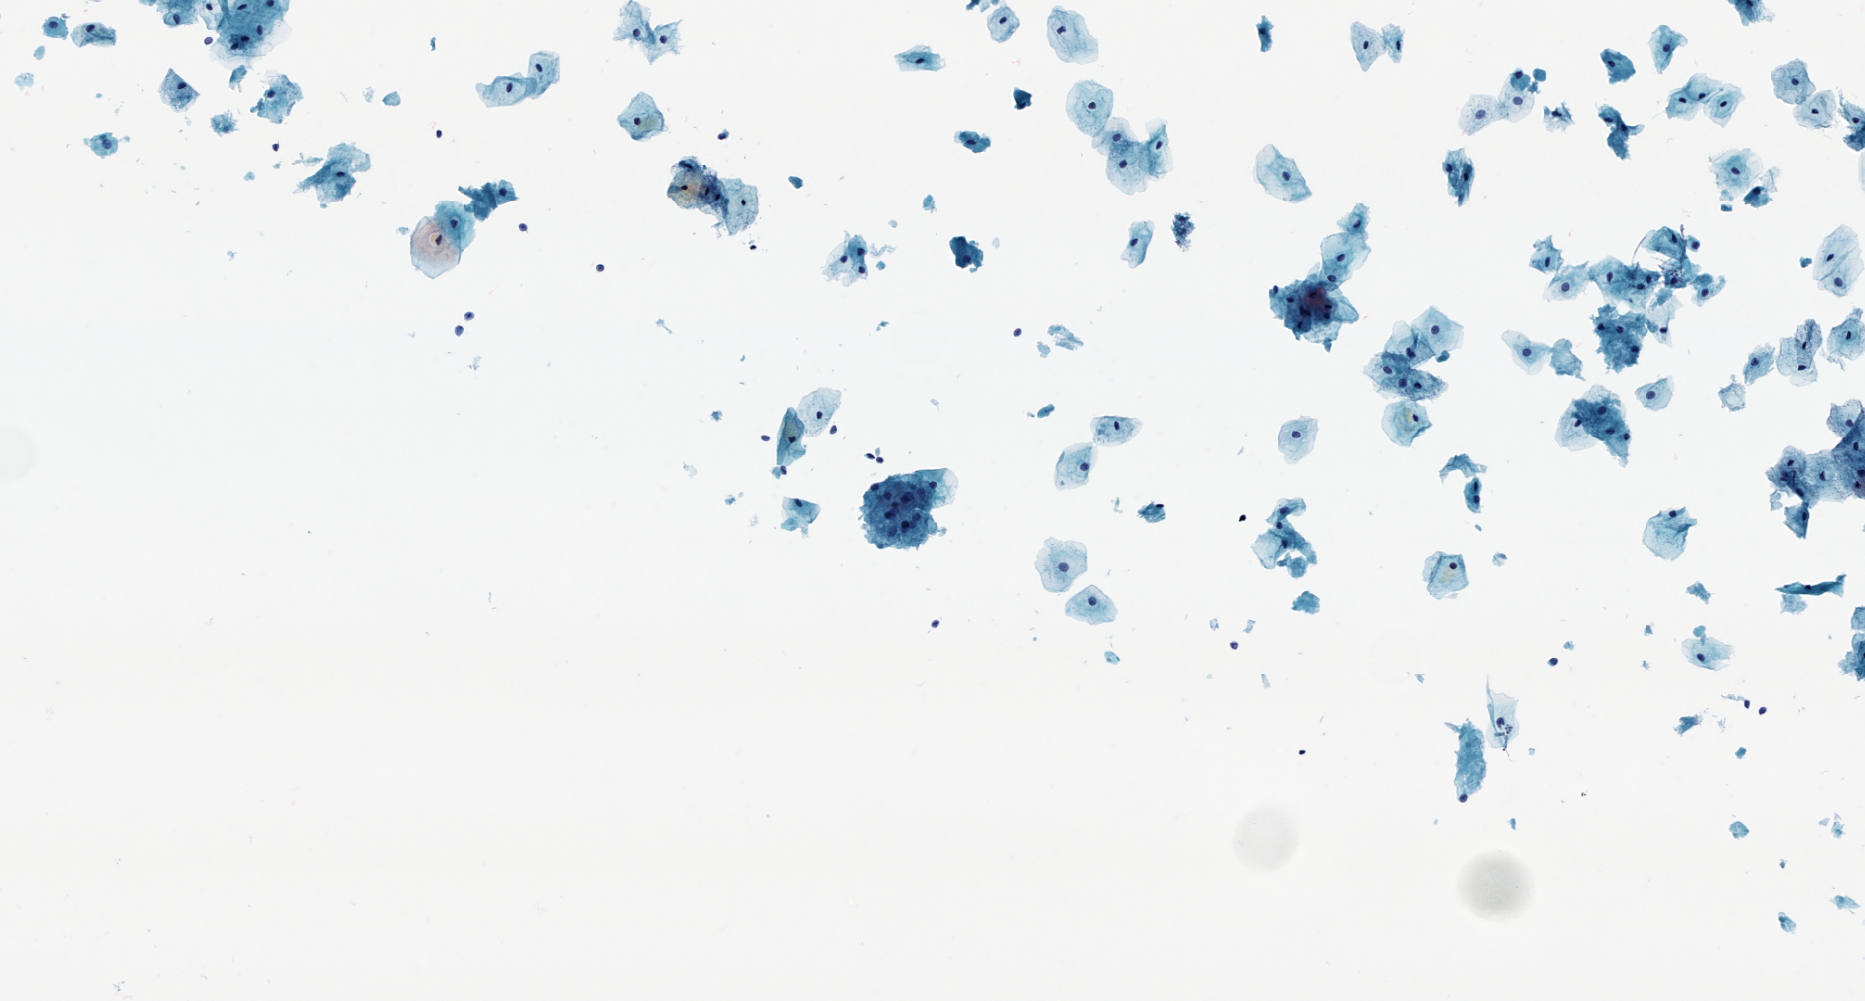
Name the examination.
Gynecologic cytology (Pap test).
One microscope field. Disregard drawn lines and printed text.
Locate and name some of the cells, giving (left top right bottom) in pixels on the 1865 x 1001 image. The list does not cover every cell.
Superficial squamous cell(s) at (745 363 856 482)
Superficial squamous cell(s) at (1057 67 1195 204)
Fungal organisms morphologically consistent with Candida spp. at (1481 683 1529 767)
Fungal organisms morphologically consistent with Candida spp. at (1619 194 1714 327)